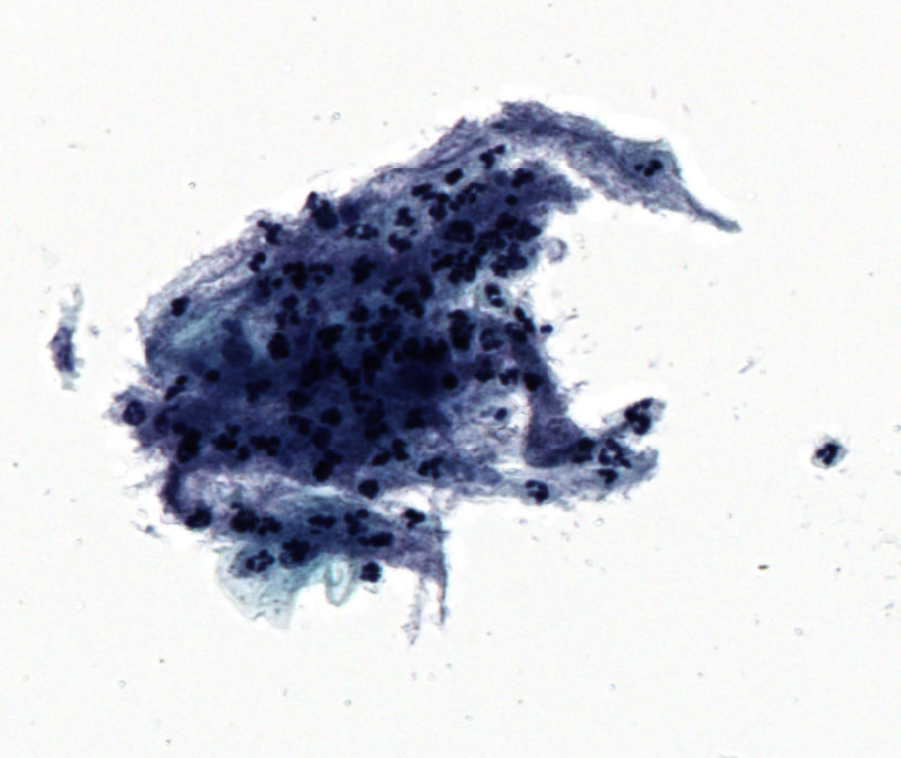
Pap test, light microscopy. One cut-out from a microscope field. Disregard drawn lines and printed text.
Polymorphonuclear neutrophil(s).